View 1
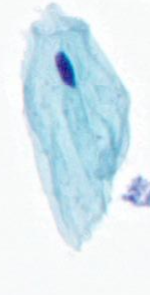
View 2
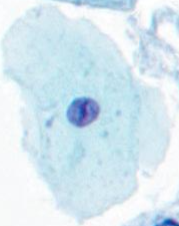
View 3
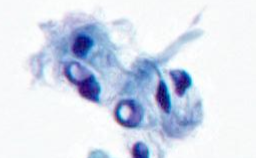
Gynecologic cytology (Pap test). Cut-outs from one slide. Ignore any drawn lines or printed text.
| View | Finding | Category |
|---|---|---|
| 1 | superficial squamous cell(s) | normal cellular component |
| 2 | intermediate squamous cell(s) | normal cellular component |
| 3 | endocervical glandular cell(s) | normal cellular component |